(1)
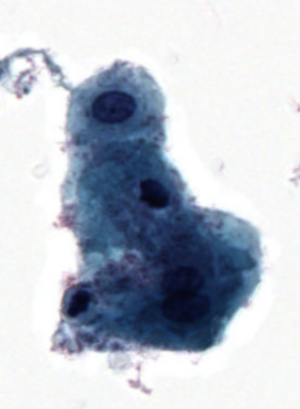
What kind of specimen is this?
Cervical Pap test under the microscope.
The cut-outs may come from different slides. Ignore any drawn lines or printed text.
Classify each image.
This shows parabasal cell(s).
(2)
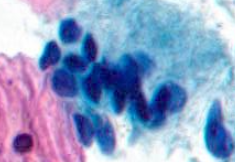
Seen here: endocervical cell(s) (category: normal cellular component).
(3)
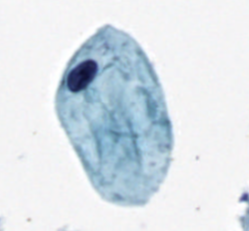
Seen here: intermediate squamous cell(s) (category: normal cellular component).
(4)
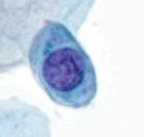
Seen here: atypical squamous cells, cannot exclude HSIL (ASC-H) (category: epithelial cell abnormality, squamous).
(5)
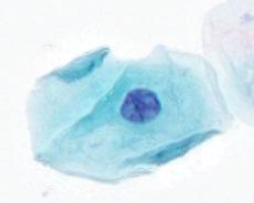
Seen here: intermediate squamous cell(s) (category: normal cellular component).
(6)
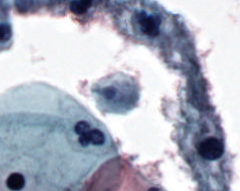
Trichomonas vaginalis.